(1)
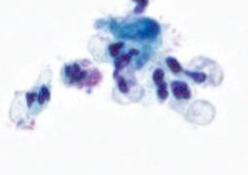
Gynecologic cytology (Pap test).
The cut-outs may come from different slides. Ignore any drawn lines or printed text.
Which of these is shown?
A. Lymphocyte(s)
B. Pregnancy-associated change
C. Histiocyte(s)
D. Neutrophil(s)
D. Neutrophil(s)
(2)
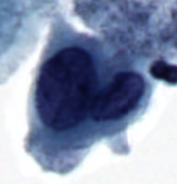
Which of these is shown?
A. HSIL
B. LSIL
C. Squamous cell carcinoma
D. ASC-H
D. ASC-H
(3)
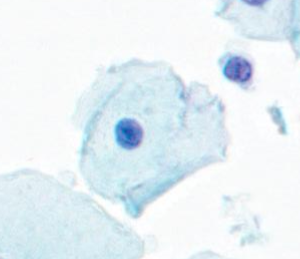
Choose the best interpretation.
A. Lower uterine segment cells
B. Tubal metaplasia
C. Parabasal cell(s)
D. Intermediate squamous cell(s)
D. Intermediate squamous cell(s)